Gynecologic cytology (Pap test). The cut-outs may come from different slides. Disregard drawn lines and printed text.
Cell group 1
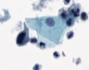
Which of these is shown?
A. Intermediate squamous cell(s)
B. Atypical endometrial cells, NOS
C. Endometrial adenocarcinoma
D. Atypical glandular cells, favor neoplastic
A. Intermediate squamous cell(s)
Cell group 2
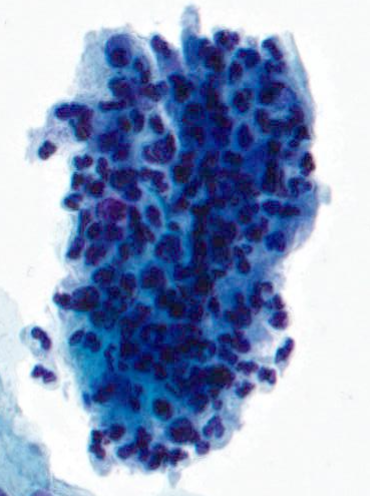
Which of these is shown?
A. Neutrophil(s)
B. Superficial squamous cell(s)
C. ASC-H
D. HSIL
A. Neutrophil(s)
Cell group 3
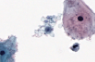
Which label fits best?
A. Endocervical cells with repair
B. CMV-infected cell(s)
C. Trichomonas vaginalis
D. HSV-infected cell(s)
C. Trichomonas vaginalis